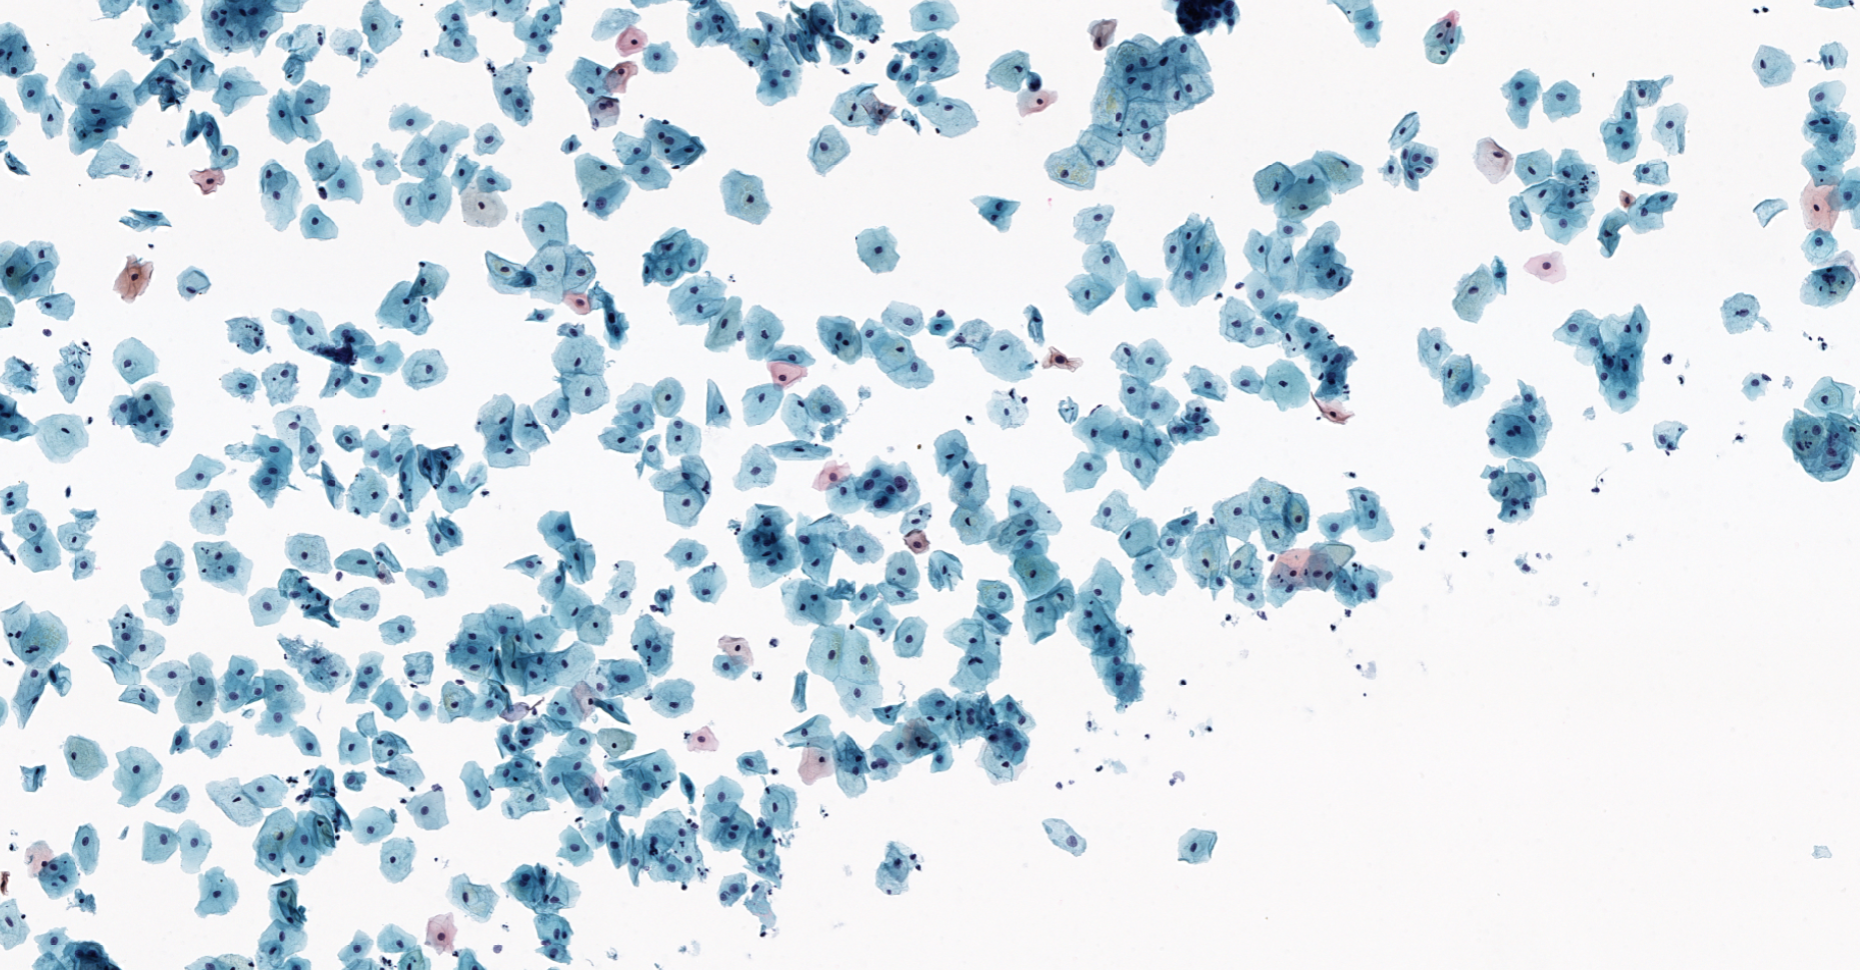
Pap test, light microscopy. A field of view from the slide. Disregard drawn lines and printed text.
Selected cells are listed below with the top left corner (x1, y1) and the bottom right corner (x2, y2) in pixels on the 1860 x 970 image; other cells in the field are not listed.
1. Low-grade squamous intraepithelial lesion (LSIL): x1=826, y1=425, x2=966, y2=530